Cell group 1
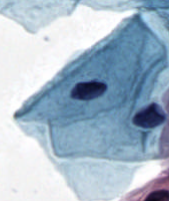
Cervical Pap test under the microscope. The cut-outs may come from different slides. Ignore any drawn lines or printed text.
Intermediate squamous cell(s). Category: normal cellular component.
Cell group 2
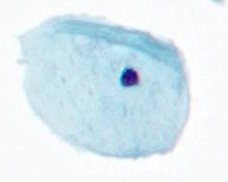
The finding here is intermediate squamous cell(s).
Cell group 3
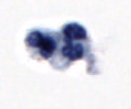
Polymorphonuclear neutrophil(s).